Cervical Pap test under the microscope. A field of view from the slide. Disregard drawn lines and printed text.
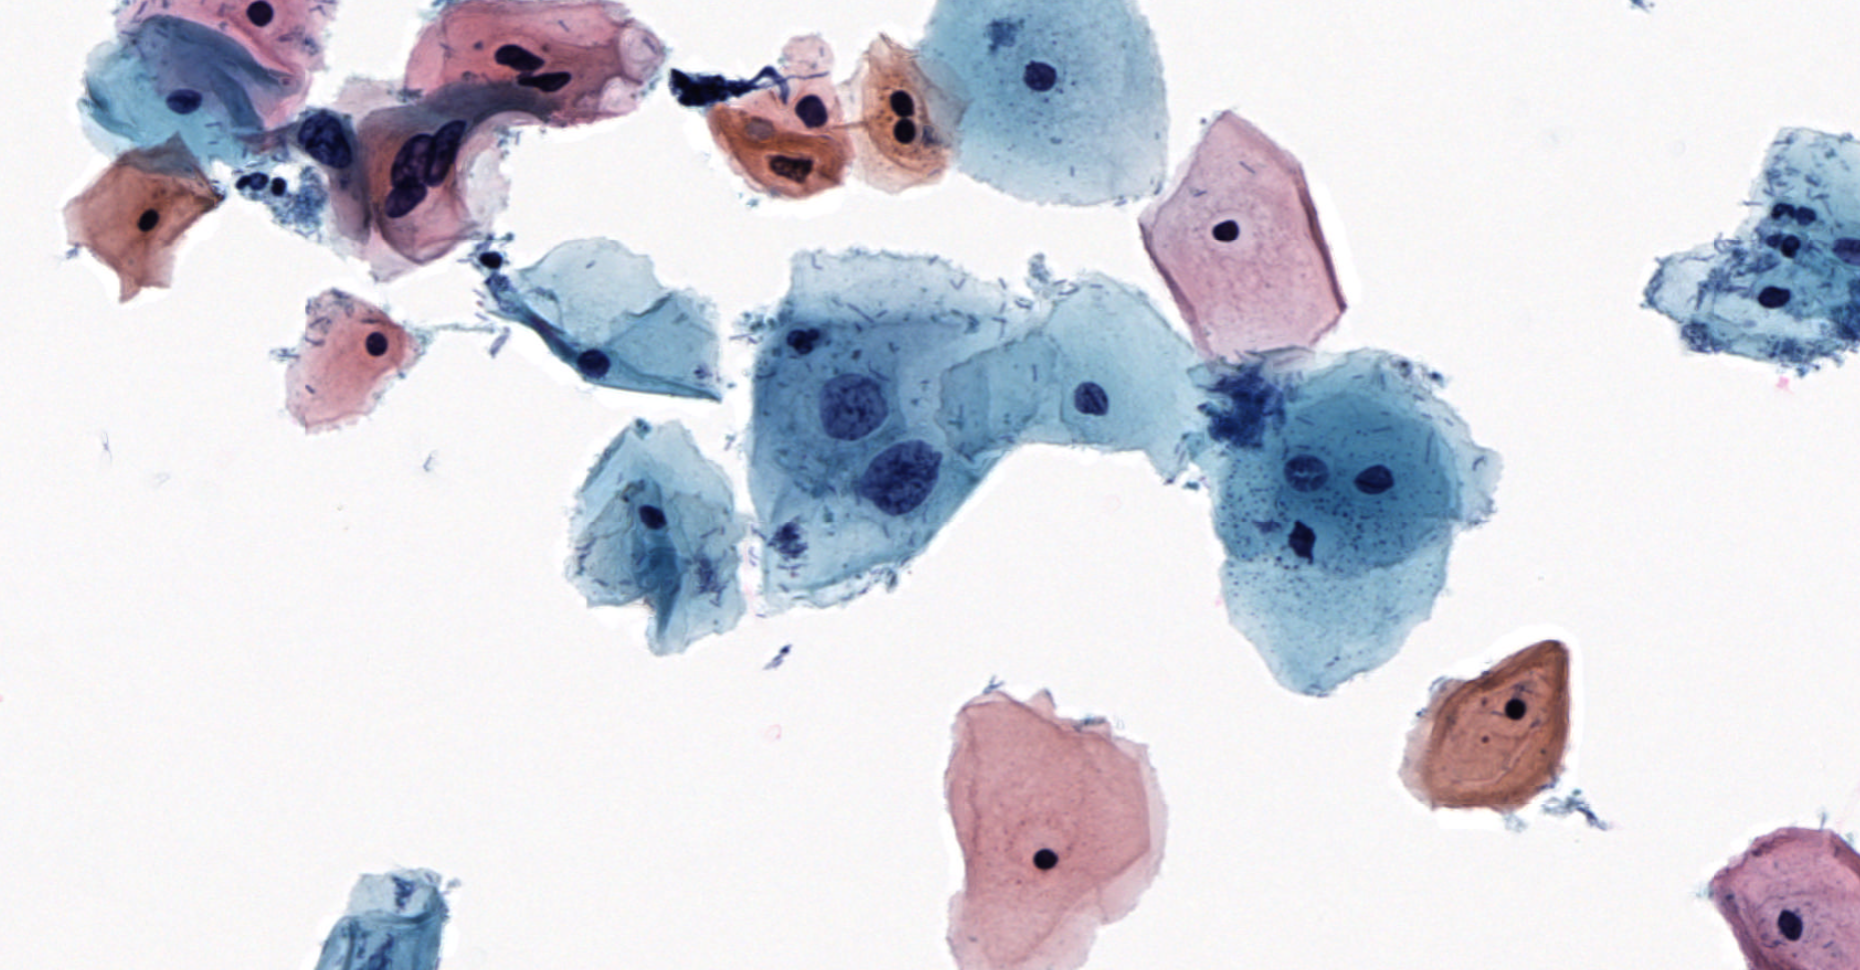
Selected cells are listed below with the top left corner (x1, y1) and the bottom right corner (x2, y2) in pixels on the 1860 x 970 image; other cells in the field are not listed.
- x1=878, y1=0, x2=1263, y2=222: superficial squamous cell(s)
- x1=903, y1=689, x2=1237, y2=965: superficial squamous cell(s)
- x1=1125, y1=335, x2=1582, y2=648: intermediate squamous cell(s)
- x1=1410, y1=646, x2=1598, y2=869: superficial squamous cell(s)
- x1=1630, y1=82, x2=1860, y2=458: superficial squamous cell(s)
- x1=1676, y1=764, x2=1856, y2=970: superficial squamous cell(s)